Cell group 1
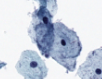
Cervical Pap test under the microscope.
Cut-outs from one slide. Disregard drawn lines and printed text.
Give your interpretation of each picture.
Seen here: shift in flora suggestive of bacterial vaginosis (category: organism).
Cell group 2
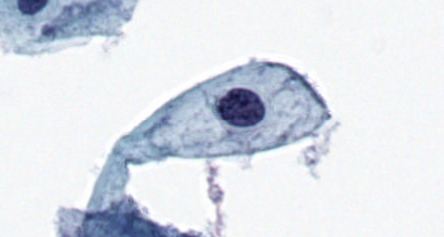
The finding here is intermediate squamous cell(s).
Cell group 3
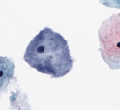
Shift in flora suggestive of bacterial vaginosis.
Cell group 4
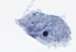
Interpretation: shift in flora suggestive of bacterial vaginosis.
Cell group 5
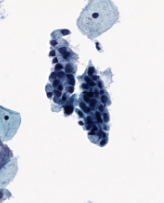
This shows endocervical glandular cell(s).
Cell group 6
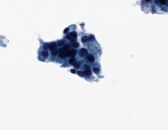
Endocervical glandular cell(s). Category: normal cellular component.
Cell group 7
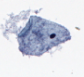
Interpretation: shift in flora suggestive of bacterial vaginosis.
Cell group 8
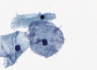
This shows shift in flora suggestive of bacterial vaginosis.